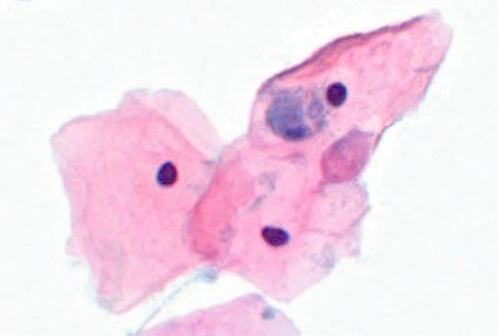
Gynecologic cytology (Pap test).
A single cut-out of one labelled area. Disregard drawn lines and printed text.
The finding here is superficial squamous cell(s).